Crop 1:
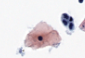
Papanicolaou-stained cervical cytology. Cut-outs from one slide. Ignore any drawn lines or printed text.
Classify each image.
Keratotic change.
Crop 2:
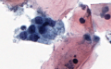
Interpretation: endocervical glandular cell(s).
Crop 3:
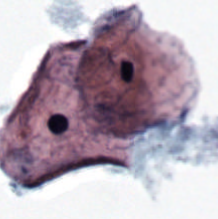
Seen here: superficial squamous cell(s) (category: normal cellular component).
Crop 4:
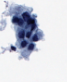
Seen here: endocervical glandular cell(s) (category: normal cellular component).
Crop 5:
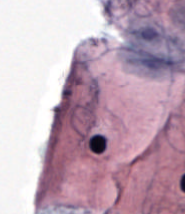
This shows superficial squamous cell(s).